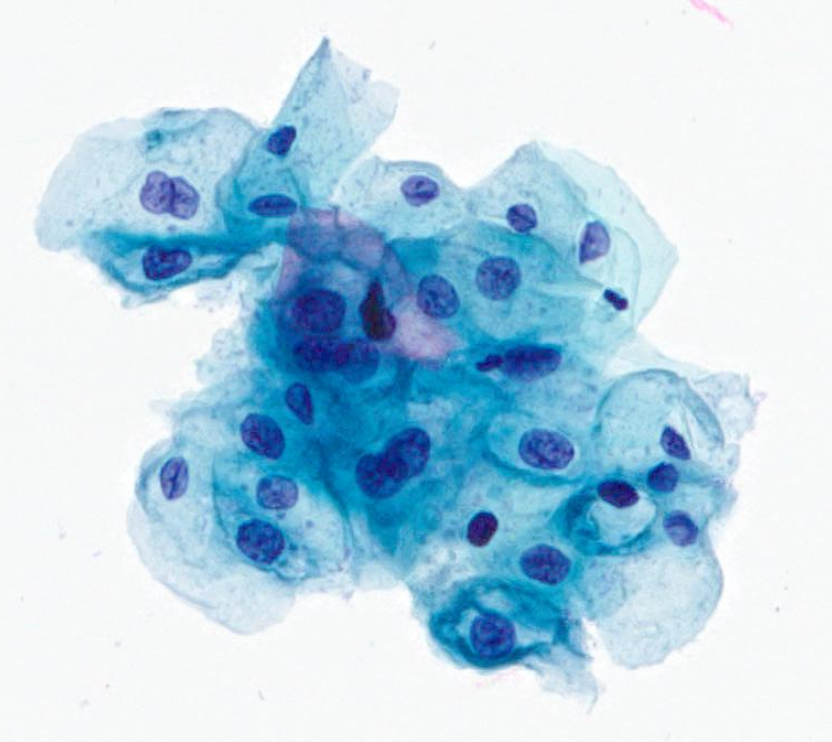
Gynecologic cytology (Pap test).
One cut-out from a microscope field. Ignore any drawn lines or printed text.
The finding here is ASC-US.